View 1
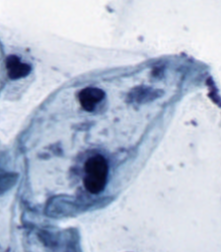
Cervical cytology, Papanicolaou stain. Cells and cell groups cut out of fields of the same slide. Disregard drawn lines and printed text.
Read as intermediate squamous cell(s).
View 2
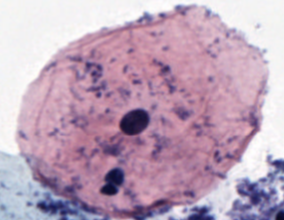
Seen here: superficial squamous cell(s) (category: normal cellular component).
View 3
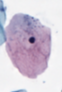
Superficial squamous cell(s). Category: normal cellular component.
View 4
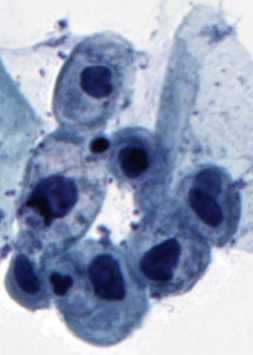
Interpretation: atypical squamous cells of undetermined significance (ASC-US).
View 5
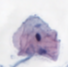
The finding here is superficial squamous cell(s).
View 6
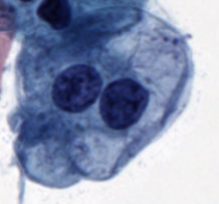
Seen here: atypical squamous cells of undetermined significance (ASC-US) (category: epithelial cell abnormality, squamous).